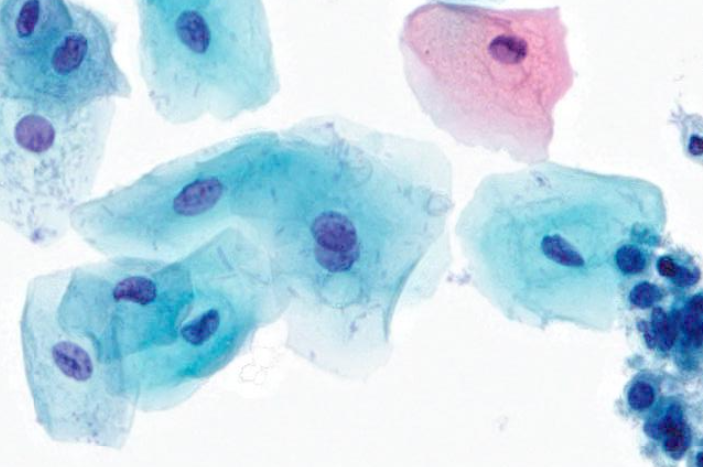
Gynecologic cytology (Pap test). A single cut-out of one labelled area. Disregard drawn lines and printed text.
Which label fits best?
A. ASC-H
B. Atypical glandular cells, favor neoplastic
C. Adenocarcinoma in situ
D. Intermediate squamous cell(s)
D. Intermediate squamous cell(s)